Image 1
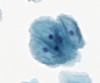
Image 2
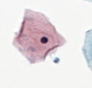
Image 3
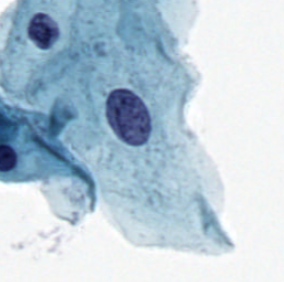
Cervical cytology, Papanicolaou stain.
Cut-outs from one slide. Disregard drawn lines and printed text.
Image 1: superficial squamous cell(s)
Image 2: superficial squamous cell(s)
Image 3: intermediate squamous cell(s)